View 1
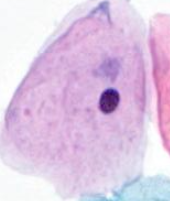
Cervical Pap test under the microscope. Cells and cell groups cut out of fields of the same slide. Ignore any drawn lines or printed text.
Finding: superficial squamous cell(s)
Category: normal cellular component
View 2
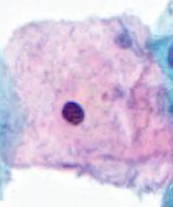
Finding: superficial squamous cell(s)
Category: normal cellular component
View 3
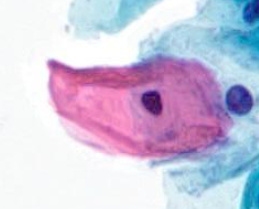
Finding: superficial squamous cell(s)
Category: normal cellular component
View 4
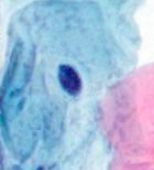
Finding: superficial squamous cell(s)
Category: normal cellular component
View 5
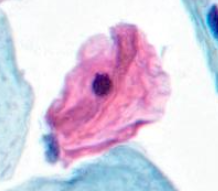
Finding: superficial squamous cell(s)
Category: normal cellular component